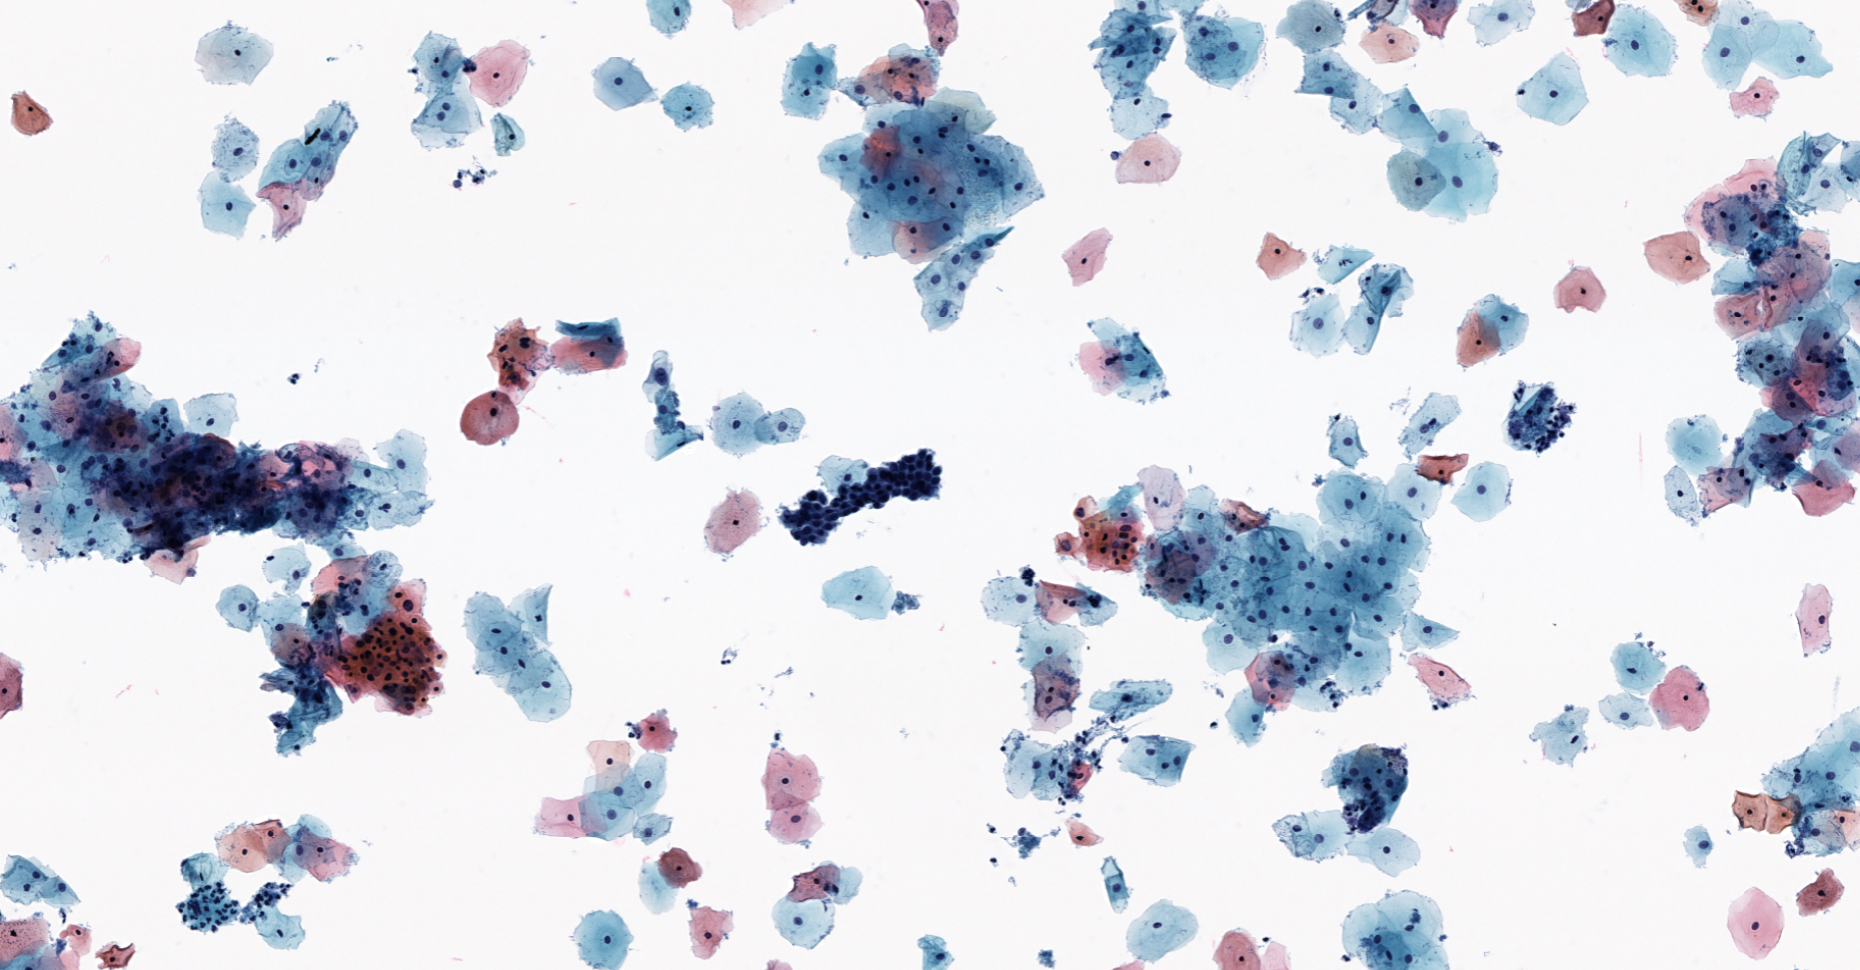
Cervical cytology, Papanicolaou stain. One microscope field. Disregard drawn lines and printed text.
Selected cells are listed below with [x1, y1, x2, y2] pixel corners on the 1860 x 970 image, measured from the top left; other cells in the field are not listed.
- [776, 436, 962, 560]: endocervical cell(s)